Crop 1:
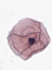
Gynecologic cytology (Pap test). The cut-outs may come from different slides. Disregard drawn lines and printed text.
Read as superficial squamous cell(s).
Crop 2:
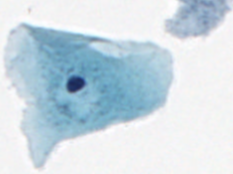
Superficial squamous cell(s). Category: normal cellular component.
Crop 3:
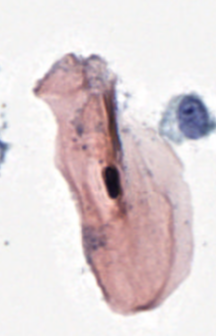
Superficial squamous cell(s).
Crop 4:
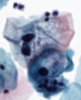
Read as low-grade squamous intraepithelial lesion (LSIL).
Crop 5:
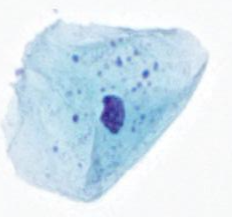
The finding here is intermediate squamous cell(s).
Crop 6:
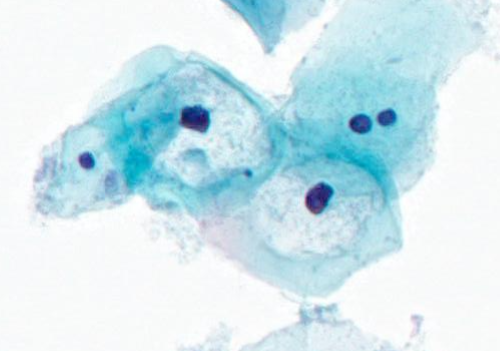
Seen here: low-grade squamous intraepithelial lesion (LSIL) (category: epithelial cell abnormality, squamous).
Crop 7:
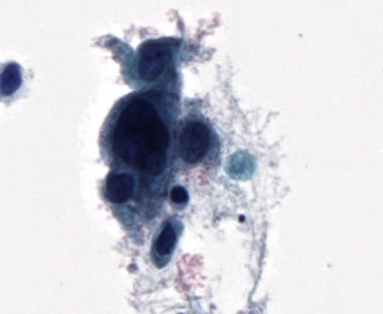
The finding here is squamous cell carcinoma (SCC).
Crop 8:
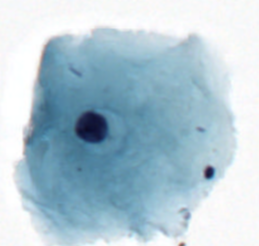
Intermediate squamous cell(s). Category: normal cellular component.